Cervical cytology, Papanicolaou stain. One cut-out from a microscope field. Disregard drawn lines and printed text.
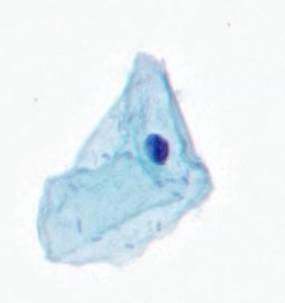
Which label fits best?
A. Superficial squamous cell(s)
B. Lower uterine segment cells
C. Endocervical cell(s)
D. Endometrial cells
A. Superficial squamous cell(s)